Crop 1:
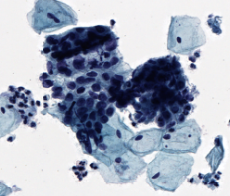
Cervical cytology, Papanicolaou stain.
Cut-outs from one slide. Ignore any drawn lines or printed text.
Interpretation: atypical glandular cells, not otherwise specified (AGC-NOS).
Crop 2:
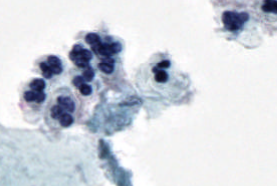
Neutrophil(s).
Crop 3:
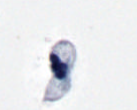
Read as neutrophil(s).
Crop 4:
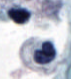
Neutrophil(s).
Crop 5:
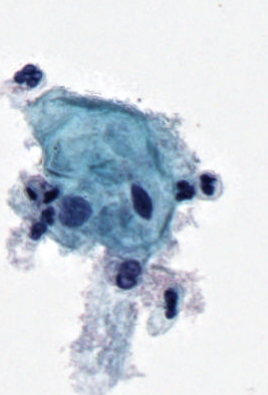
This shows intermediate squamous cell(s).